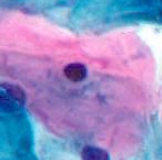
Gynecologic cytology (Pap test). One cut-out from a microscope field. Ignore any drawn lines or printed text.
Superficial squamous cell(s). Category: normal cellular component.